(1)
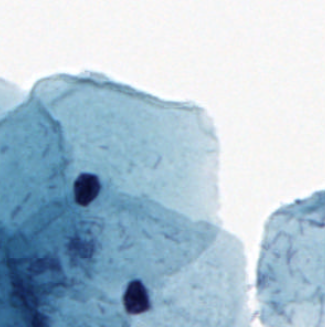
Cervical cytology, Papanicolaou stain.
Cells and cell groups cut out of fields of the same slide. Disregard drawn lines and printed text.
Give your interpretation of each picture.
This shows intermediate squamous cell(s).
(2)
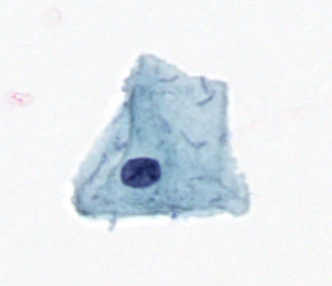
Intermediate squamous cell(s). Category: normal cellular component.
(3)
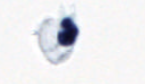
Read as neutrophil(s).